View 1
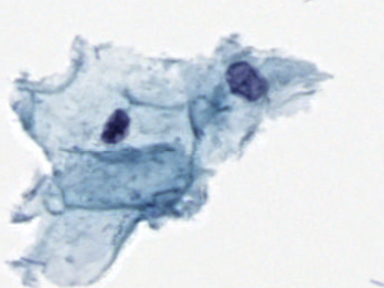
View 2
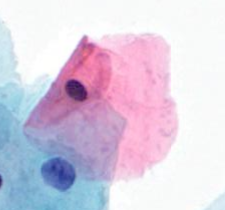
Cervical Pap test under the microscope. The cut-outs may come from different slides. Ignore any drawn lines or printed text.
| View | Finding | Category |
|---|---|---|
| 1 | intermediate squamous cell(s) | normal cellular component |
| 2 | superficial squamous cell(s) | normal cellular component |